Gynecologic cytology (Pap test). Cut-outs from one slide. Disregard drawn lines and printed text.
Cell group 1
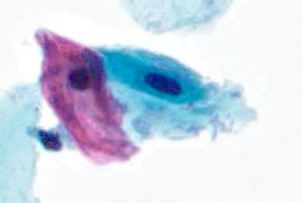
This shows ASC-US.
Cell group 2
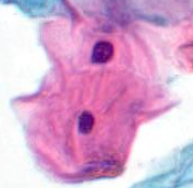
The finding here is superficial squamous cell(s).